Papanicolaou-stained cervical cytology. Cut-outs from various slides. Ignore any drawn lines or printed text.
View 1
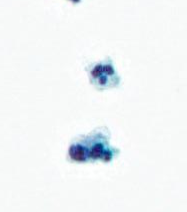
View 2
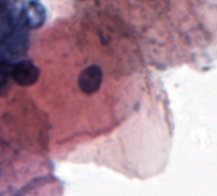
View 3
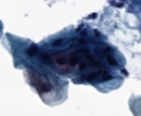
{"view_1": "neutrophil(s)", "view_2": "superficial squamous cell(s)", "view_3": "superficial squamous cell(s)"}